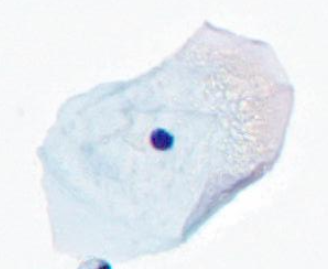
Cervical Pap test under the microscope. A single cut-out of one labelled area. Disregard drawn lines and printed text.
Finding: superficial squamous cell(s)
Category: normal cellular component